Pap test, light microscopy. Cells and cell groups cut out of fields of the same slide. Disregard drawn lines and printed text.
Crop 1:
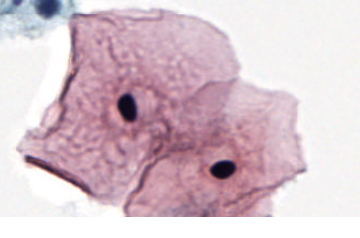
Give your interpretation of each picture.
This shows superficial squamous cell(s).
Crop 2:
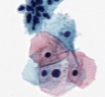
Read as Gardnerella vaginalis (shift in flora suggestive of bacterial vaginosis).
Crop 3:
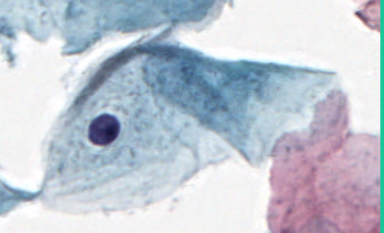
Seen here: intermediate squamous cell(s) (category: normal cellular component).
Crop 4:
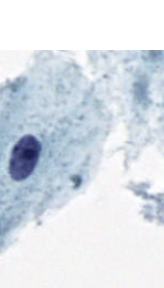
The finding here is Gardnerella vaginalis (shift in flora suggestive of bacterial vaginosis).
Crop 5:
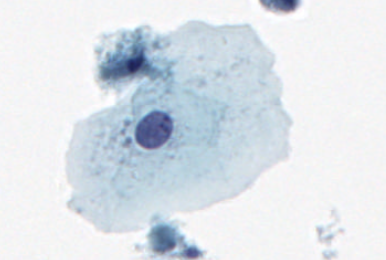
Intermediate squamous cell(s).